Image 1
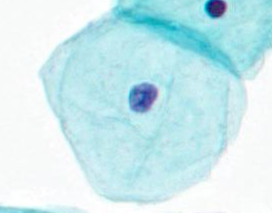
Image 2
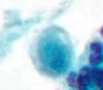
Pap test, light microscopy.
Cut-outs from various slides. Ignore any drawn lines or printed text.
Image 1: intermediate squamous cell(s)
Image 2: Trichomonas vaginalis